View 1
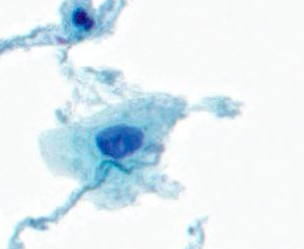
Pap test, light microscopy.
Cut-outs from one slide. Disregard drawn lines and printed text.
Squamous metaplasia.
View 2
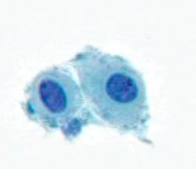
Read as parabasal cell(s).
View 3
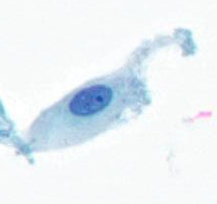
Seen here: parabasal cell(s) (category: normal cellular component).
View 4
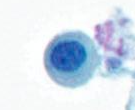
Read as parabasal cell(s).
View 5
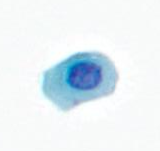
The finding here is parabasal cell(s).